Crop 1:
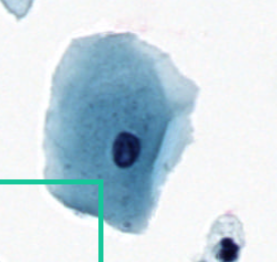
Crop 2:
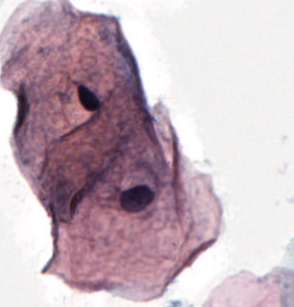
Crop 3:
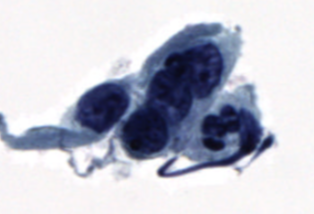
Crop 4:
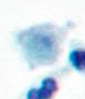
Cervical Pap test under the microscope.
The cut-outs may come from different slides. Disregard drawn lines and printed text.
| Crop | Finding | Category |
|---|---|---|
| 1 | squamous metaplasia | non-neoplastic finding |
| 2 | superficial squamous cell(s) | normal cellular component |
| 3 | HSIL | epithelial cell abnormality, squamous |
| 4 | Trichomonas vaginalis | organism |